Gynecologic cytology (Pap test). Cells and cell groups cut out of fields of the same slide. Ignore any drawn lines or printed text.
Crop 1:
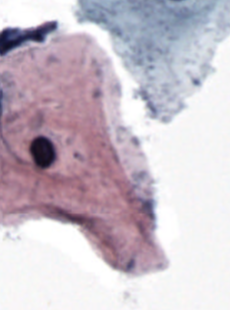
Finding: superficial squamous cell(s)
Category: normal cellular component
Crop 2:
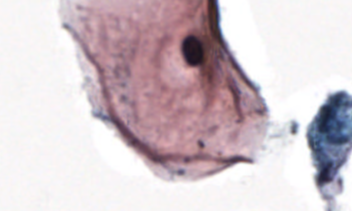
Finding: superficial squamous cell(s)
Category: normal cellular component
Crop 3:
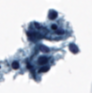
Finding: endocervical cell(s)
Category: normal cellular component
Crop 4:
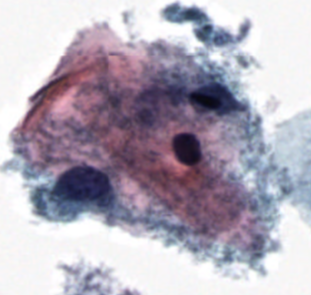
Finding: Gardnerella vaginalis
Category: organism
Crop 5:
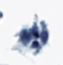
Finding: endocervical cell(s)
Category: normal cellular component